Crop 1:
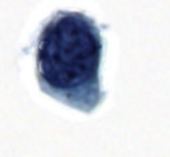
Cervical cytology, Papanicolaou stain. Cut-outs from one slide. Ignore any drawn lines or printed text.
Finding: high-grade squamous intraepithelial lesion (HSIL)
Category: epithelial cell abnormality, squamous
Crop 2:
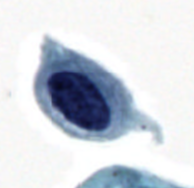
Finding: atypical squamous cells, cannot exclude HSIL (ASC-H)
Category: epithelial cell abnormality, squamous
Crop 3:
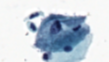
Finding: Gardnerella vaginalis
Category: organism
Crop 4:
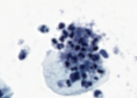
Finding: neutrophil(s)
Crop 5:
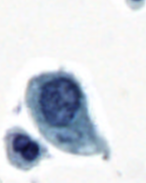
Finding: atypical squamous cells, cannot exclude HSIL (ASC-H)
Category: epithelial cell abnormality, squamous
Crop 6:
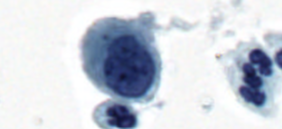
Finding: high-grade squamous intraepithelial lesion (HSIL)
Category: epithelial cell abnormality, squamous
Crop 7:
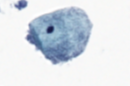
Finding: Gardnerella vaginalis
Category: organism
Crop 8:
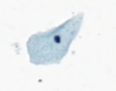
Finding: superficial squamous cell(s)
Category: normal cellular component